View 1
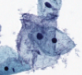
Pap test, light microscopy.
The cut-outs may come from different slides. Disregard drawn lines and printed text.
{"finding": "Gardnerella vaginalis", "category": "organism"}
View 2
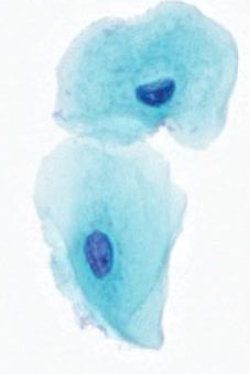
{"finding": "intermediate squamous cell(s)", "category": "normal cellular component"}
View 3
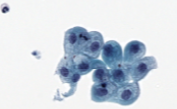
{"finding": "squamous metaplasia", "category": "non-neoplastic finding"}